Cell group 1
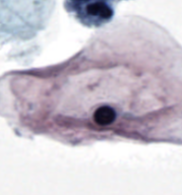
Cervical cytology, Papanicolaou stain.
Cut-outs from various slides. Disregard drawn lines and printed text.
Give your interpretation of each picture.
Interpretation: superficial squamous cell(s).
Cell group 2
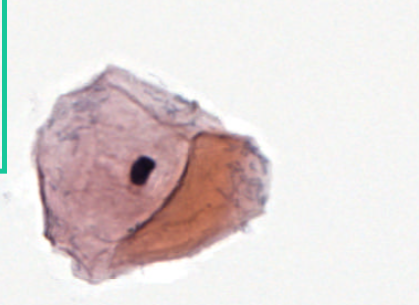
Superficial squamous cell(s).
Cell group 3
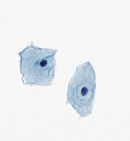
Intermediate squamous cell(s). Category: normal cellular component.
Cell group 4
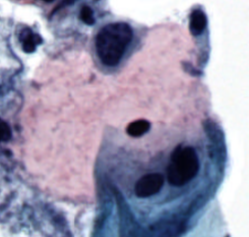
Superficial squamous cell(s).
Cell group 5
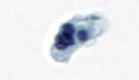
Polymorphonuclear neutrophil(s).
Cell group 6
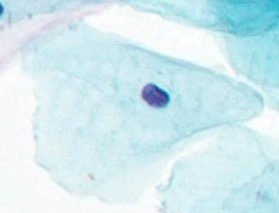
This shows intermediate squamous cell(s).